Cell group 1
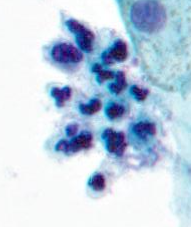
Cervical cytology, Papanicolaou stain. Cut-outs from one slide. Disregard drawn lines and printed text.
Read as polymorphonuclear neutrophil(s).
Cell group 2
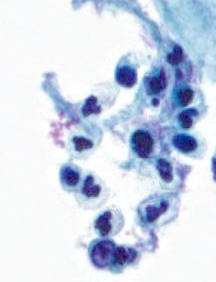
The finding here is polymorphonuclear neutrophil(s).
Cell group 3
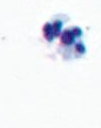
This shows polymorphonuclear neutrophil(s).
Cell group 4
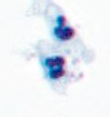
The finding here is polymorphonuclear neutrophil(s).
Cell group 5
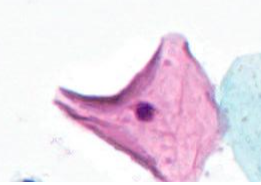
The finding here is superficial squamous cell(s).
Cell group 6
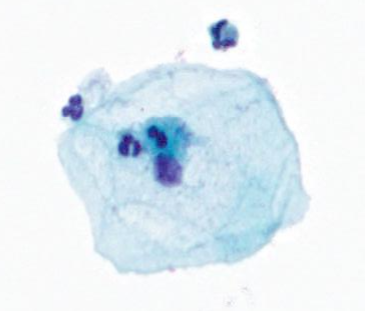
Intermediate squamous cell(s).